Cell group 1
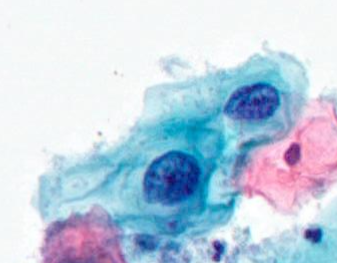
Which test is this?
Pap test, light microscopy.
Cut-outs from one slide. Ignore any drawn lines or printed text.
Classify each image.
Interpretation: low-grade squamous intraepithelial lesion (LSIL).
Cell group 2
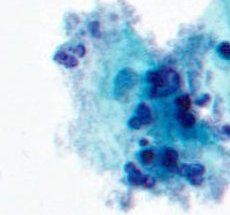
The finding here is neutrophil(s).
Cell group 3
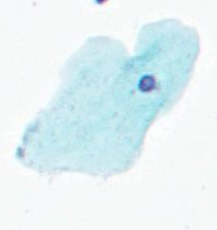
The finding here is superficial squamous cell(s).